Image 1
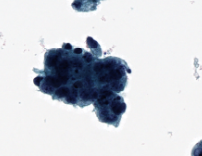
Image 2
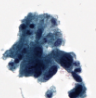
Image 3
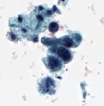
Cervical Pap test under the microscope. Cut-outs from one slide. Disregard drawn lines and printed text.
Image 1: HSIL
Image 2: HSIL
Image 3: HSIL